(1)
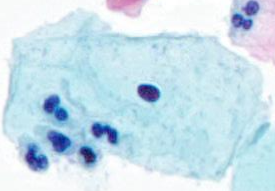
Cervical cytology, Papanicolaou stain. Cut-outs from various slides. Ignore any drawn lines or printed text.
Finding: superficial squamous cell(s)
Category: normal cellular component
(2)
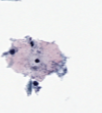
Finding: Gardnerella vaginalis
Category: organism
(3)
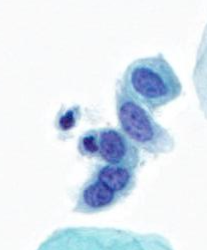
Finding: HSIL
Category: epithelial cell abnormality, squamous
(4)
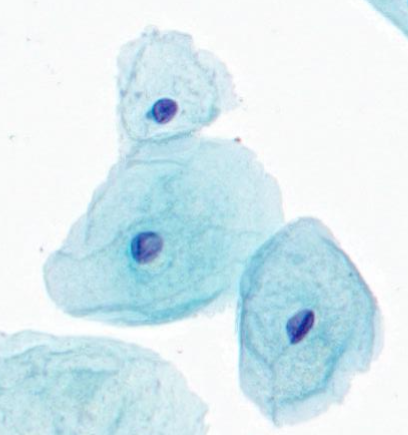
Finding: intermediate squamous cell(s)
Category: normal cellular component
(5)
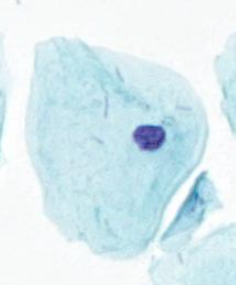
Finding: superficial squamous cell(s)
Category: normal cellular component